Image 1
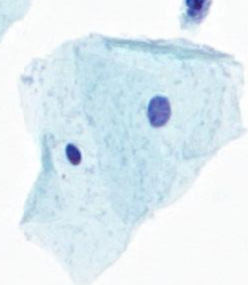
Pap test, light microscopy.
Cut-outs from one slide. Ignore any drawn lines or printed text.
Finding: intermediate squamous cell(s)
Category: normal cellular component
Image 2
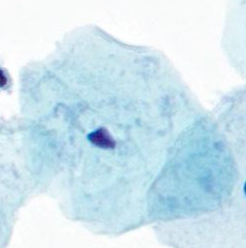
Finding: superficial squamous cell(s)
Category: normal cellular component
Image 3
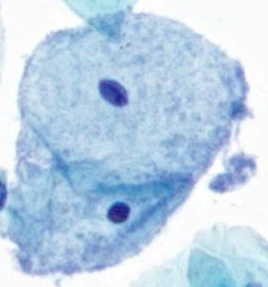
Finding: Gardnerella vaginalis (shift in flora suggestive of bacterial vaginosis)
Category: organism
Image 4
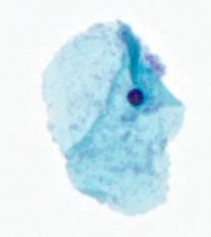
Finding: intermediate squamous cell(s)
Category: normal cellular component
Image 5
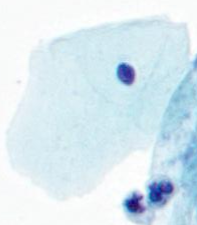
Finding: intermediate squamous cell(s)
Category: normal cellular component
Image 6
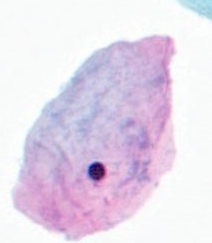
Finding: superficial squamous cell(s)
Category: normal cellular component